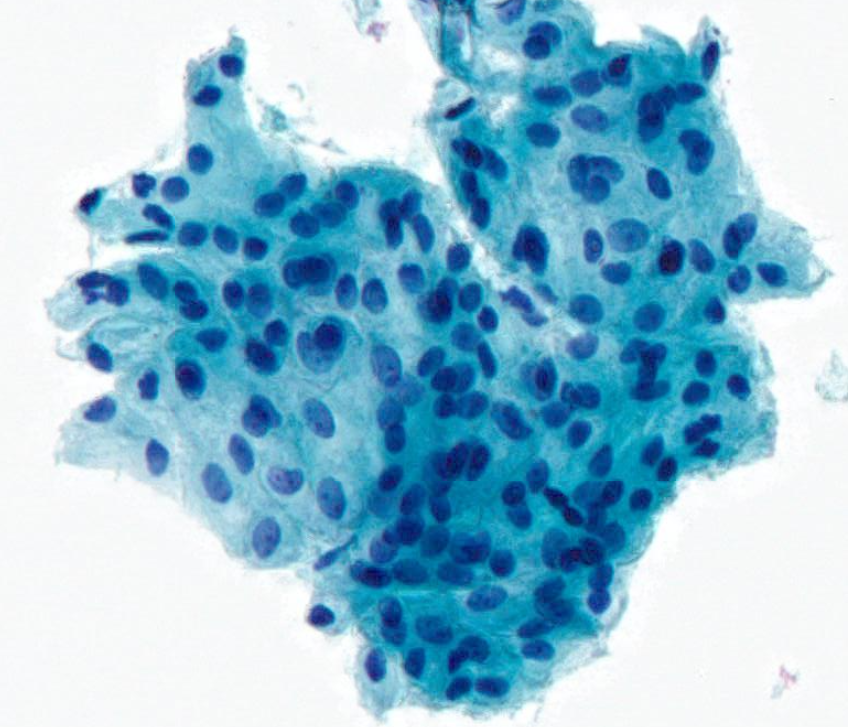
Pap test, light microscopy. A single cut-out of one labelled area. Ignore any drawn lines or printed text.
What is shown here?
This shows squamous metaplasia.